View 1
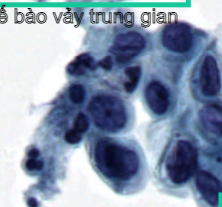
Papanicolaou-stained cervical cytology.
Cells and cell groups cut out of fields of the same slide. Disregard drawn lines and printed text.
Seen here: HSIL (category: epithelial cell abnormality, squamous).
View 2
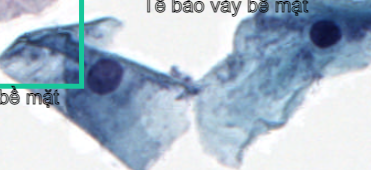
The finding here is intermediate squamous cell(s).
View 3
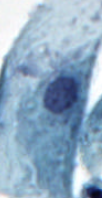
Interpretation: intermediate squamous cell(s).
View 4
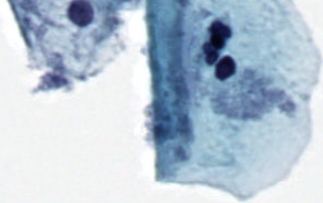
Intermediate squamous cell(s). Category: normal cellular component.
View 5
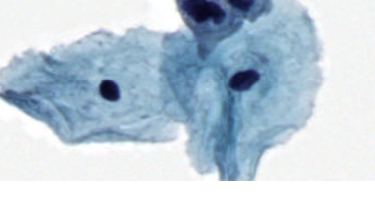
Read as superficial squamous cell(s).
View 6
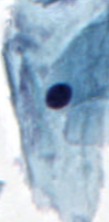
Superficial squamous cell(s).